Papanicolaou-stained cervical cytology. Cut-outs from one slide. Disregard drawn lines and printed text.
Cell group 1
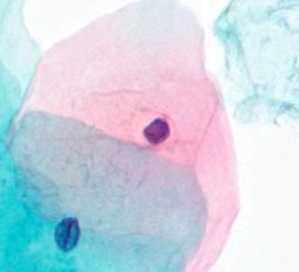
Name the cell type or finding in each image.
Read as superficial squamous cell(s).
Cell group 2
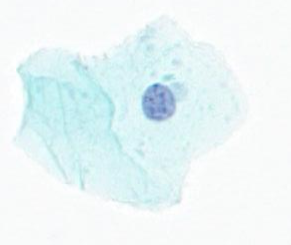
Interpretation: intermediate squamous cell(s).
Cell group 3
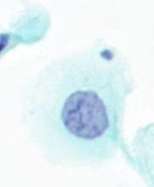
This shows LSIL.
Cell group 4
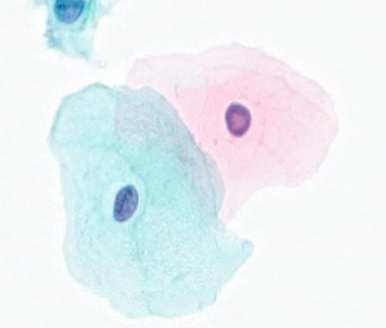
Interpretation: superficial squamous cell(s).
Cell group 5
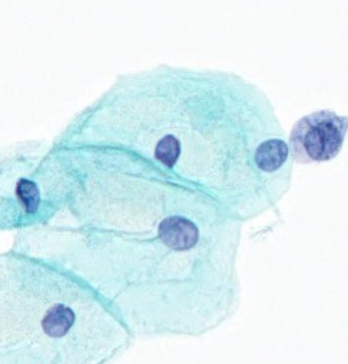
Seen here: intermediate squamous cell(s) (category: normal cellular component).
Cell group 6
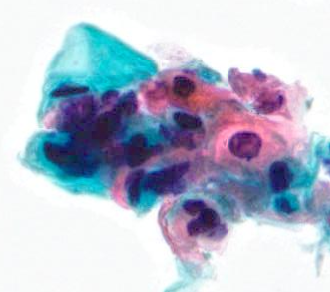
This shows ASC-H.